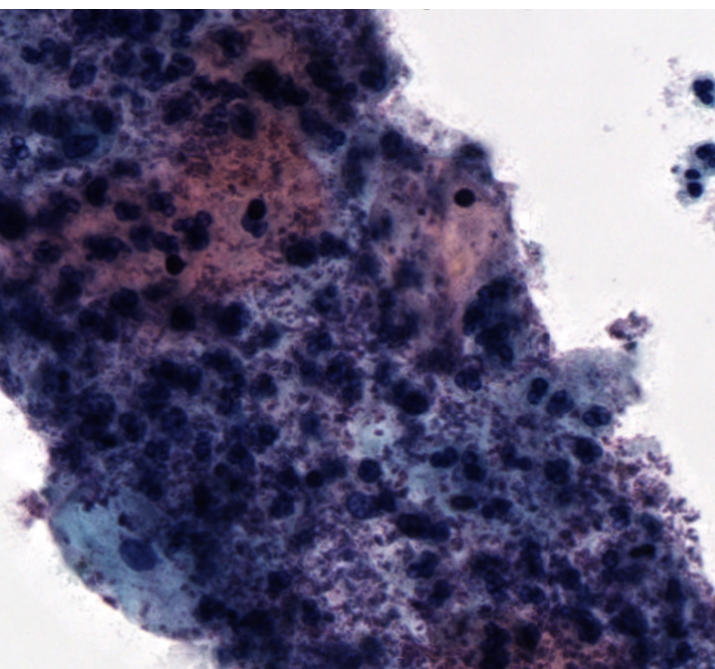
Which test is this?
Papanicolaou-stained cervical cytology.
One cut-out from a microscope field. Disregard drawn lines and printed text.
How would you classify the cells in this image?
Interpretation: polymorphonuclear neutrophil(s).